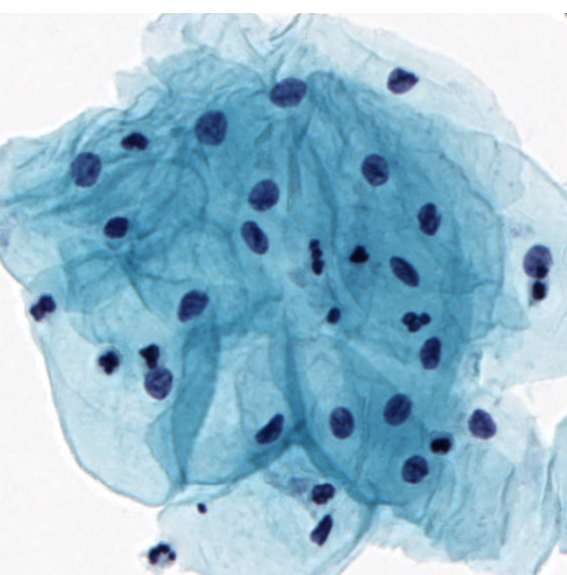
Pap test, light microscopy.
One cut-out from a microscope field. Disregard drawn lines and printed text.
Seen here: intermediate squamous cell(s) (category: normal cellular component).